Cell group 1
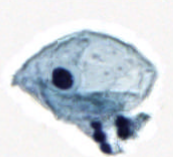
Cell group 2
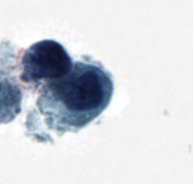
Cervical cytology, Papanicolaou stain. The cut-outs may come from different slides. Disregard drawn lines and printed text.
Cell group 1: intermediate squamous cell(s)
Cell group 2: high-grade squamous intraepithelial lesion (HSIL)